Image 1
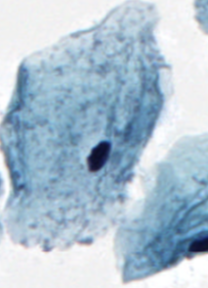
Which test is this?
Papanicolaou-stained cervical cytology.
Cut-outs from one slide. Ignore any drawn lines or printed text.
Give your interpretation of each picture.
Seen here: superficial squamous cell(s) (category: normal cellular component).
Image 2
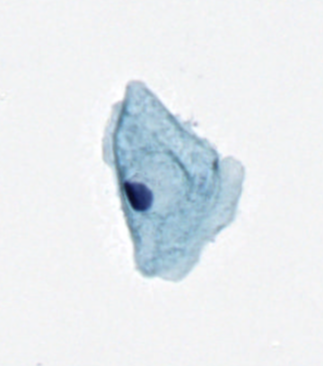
Read as intermediate squamous cell(s).
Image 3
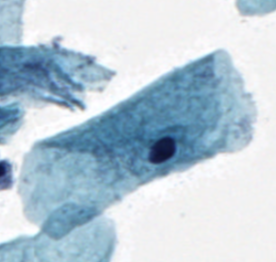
Read as intermediate squamous cell(s).